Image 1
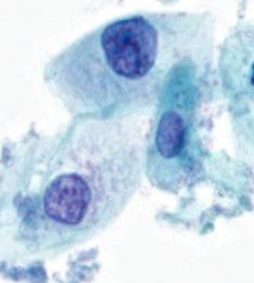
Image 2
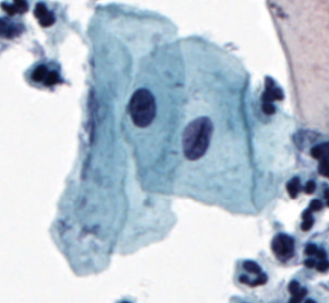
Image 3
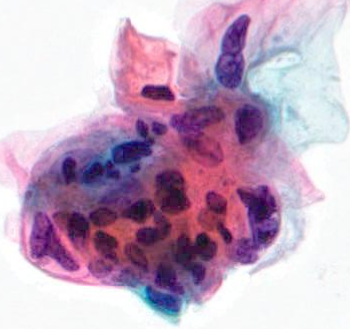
Gynecologic cytology (Pap test).
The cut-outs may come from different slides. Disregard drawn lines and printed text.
Image 1: low-grade squamous intraepithelial lesion (LSIL)
Image 2: intermediate squamous cell(s)
Image 3: HSIL